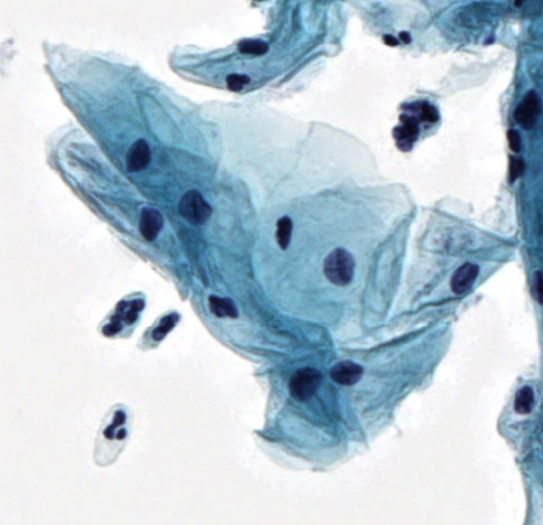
Papanicolaou-stained cervical cytology.
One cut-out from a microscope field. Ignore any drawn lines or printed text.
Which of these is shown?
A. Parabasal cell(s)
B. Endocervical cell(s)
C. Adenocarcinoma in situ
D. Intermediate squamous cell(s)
D. Intermediate squamous cell(s)